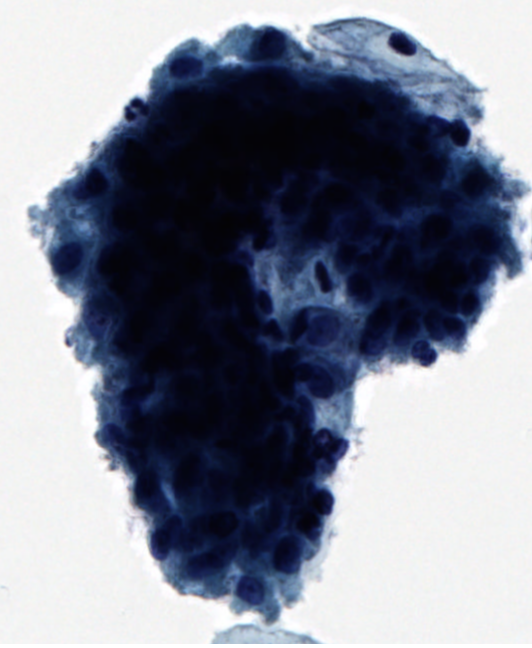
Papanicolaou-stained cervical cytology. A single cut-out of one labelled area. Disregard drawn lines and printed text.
{"finding": "parabasal cell(s)", "category": "normal cellular component"}